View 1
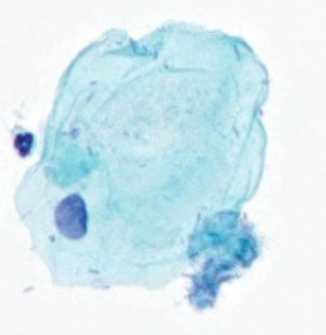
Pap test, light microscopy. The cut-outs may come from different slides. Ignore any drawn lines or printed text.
Seen here: intermediate squamous cell(s) (category: normal cellular component).
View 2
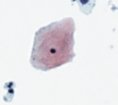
Superficial squamous cell(s). Category: normal cellular component.
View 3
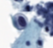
ASC-H. Category: epithelial cell abnormality, squamous.
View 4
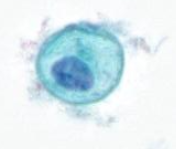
Squamous metaplasia. Category: non-neoplastic finding.